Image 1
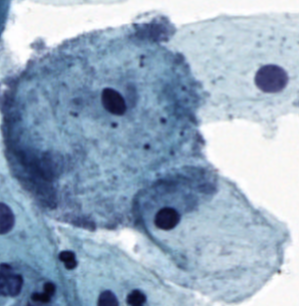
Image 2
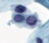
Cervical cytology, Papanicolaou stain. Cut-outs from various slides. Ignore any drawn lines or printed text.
{"image_1": "Gardnerella vaginalis", "image_2": "ASC-H"}